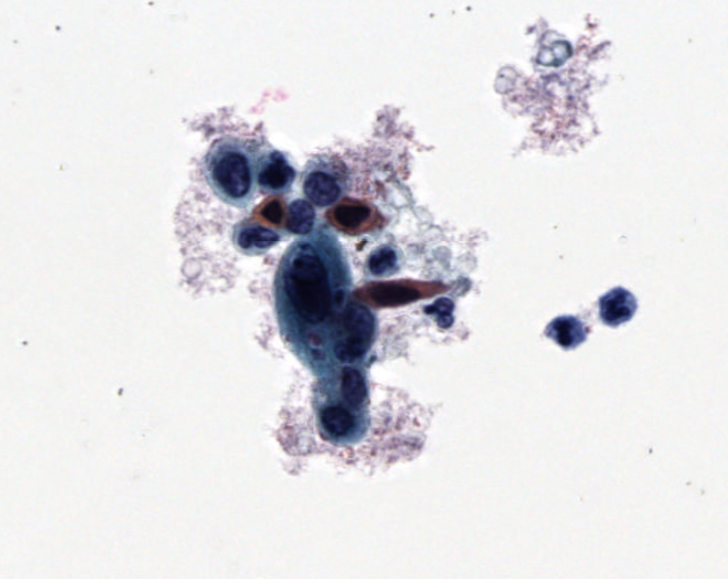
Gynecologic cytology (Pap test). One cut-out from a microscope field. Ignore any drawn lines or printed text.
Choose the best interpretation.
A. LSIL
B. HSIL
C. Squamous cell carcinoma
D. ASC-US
C. Squamous cell carcinoma